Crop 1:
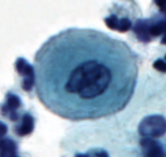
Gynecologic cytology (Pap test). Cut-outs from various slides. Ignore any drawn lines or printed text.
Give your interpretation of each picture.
Seen here: parabasal cell(s) (category: normal cellular component).
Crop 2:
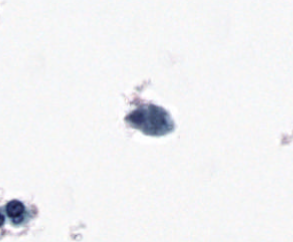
Seen here: Trichomonas vaginalis (category: organism).
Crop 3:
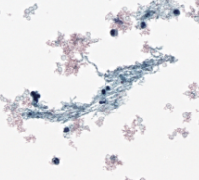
Seen here: fungal organisms morphologically consistent with Candida spp. (category: organism).
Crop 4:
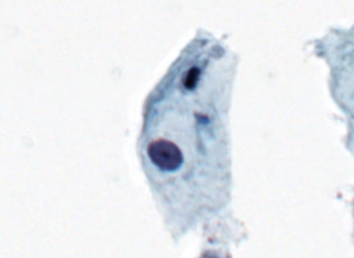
The finding here is intermediate squamous cell(s).
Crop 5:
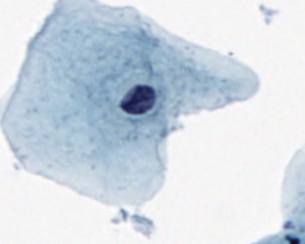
Read as intermediate squamous cell(s).
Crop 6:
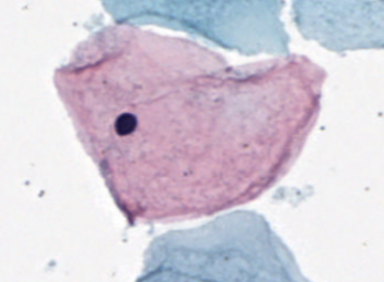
Superficial squamous cell(s).
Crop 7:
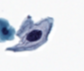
The finding here is LSIL.
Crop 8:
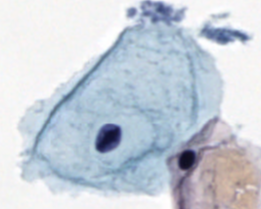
Read as intermediate squamous cell(s).